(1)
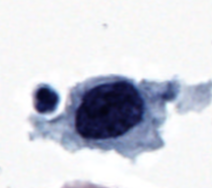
Pap test, light microscopy.
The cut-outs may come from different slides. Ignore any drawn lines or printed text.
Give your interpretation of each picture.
This shows high-grade squamous intraepithelial lesion (HSIL).
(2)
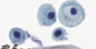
This shows parabasal cell(s).
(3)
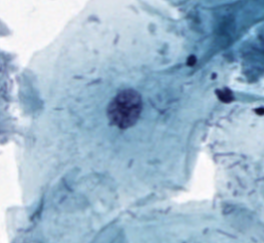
Interpretation: intermediate squamous cell(s).